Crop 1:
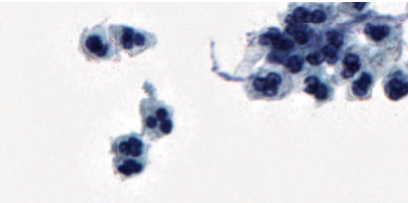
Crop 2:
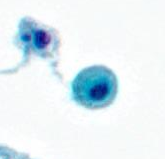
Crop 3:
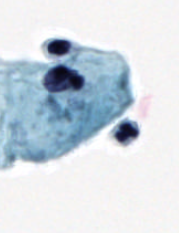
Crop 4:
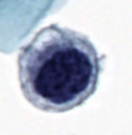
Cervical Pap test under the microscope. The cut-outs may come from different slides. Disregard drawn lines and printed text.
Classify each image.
Crop 1: polymorphonuclear neutrophil(s)
Crop 2: parabasal cell(s)
Crop 3: intermediate squamous cell(s)
Crop 4: high-grade squamous intraepithelial lesion (HSIL)